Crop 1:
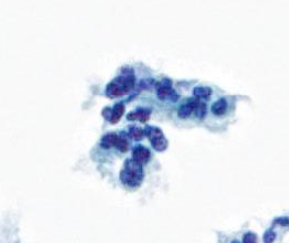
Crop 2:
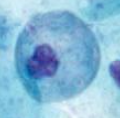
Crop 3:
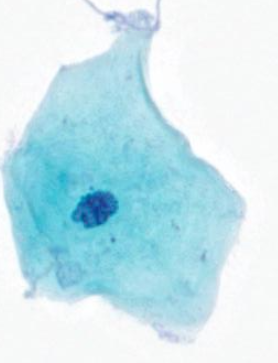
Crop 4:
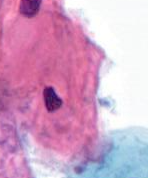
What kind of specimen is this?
Pap test, light microscopy.
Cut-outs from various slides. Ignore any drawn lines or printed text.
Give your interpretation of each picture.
Crop 1: polymorphonuclear neutrophil(s)
Crop 2: squamous metaplasia
Crop 3: intermediate squamous cell(s)
Crop 4: superficial squamous cell(s)